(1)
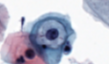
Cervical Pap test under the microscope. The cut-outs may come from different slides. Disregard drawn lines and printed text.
The finding here is LSIL.
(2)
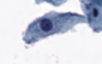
Read as squamous metaplasia.
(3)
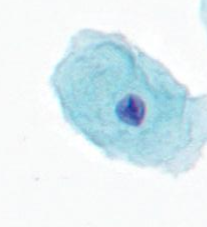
Read as intermediate squamous cell(s).
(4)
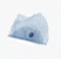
Interpretation: superficial squamous cell(s).